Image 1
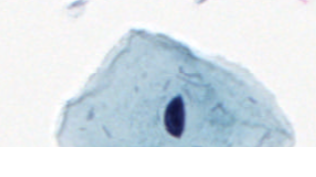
Cervical cytology, Papanicolaou stain.
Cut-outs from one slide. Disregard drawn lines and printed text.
The finding here is superficial squamous cell(s).
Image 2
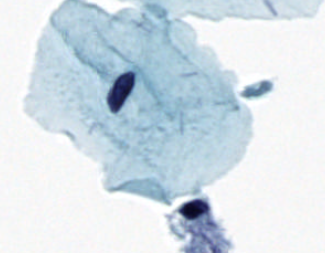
Intermediate squamous cell(s).
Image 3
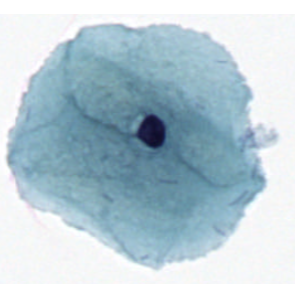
Read as intermediate squamous cell(s).
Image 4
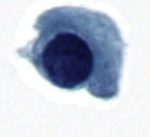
Interpretation: atypical squamous cells, cannot exclude HSIL (ASC-H).
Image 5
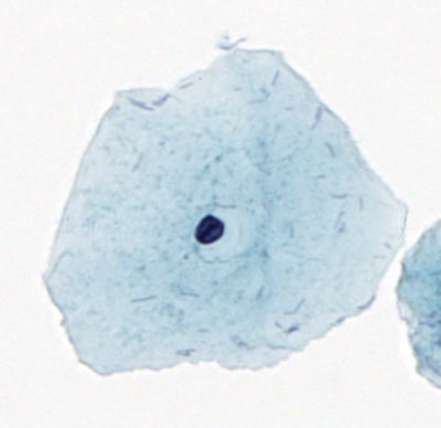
Superficial squamous cell(s). Category: normal cellular component.
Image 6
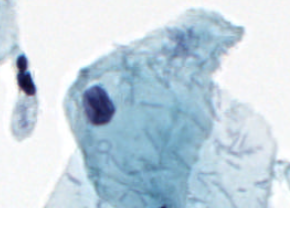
The finding here is intermediate squamous cell(s).